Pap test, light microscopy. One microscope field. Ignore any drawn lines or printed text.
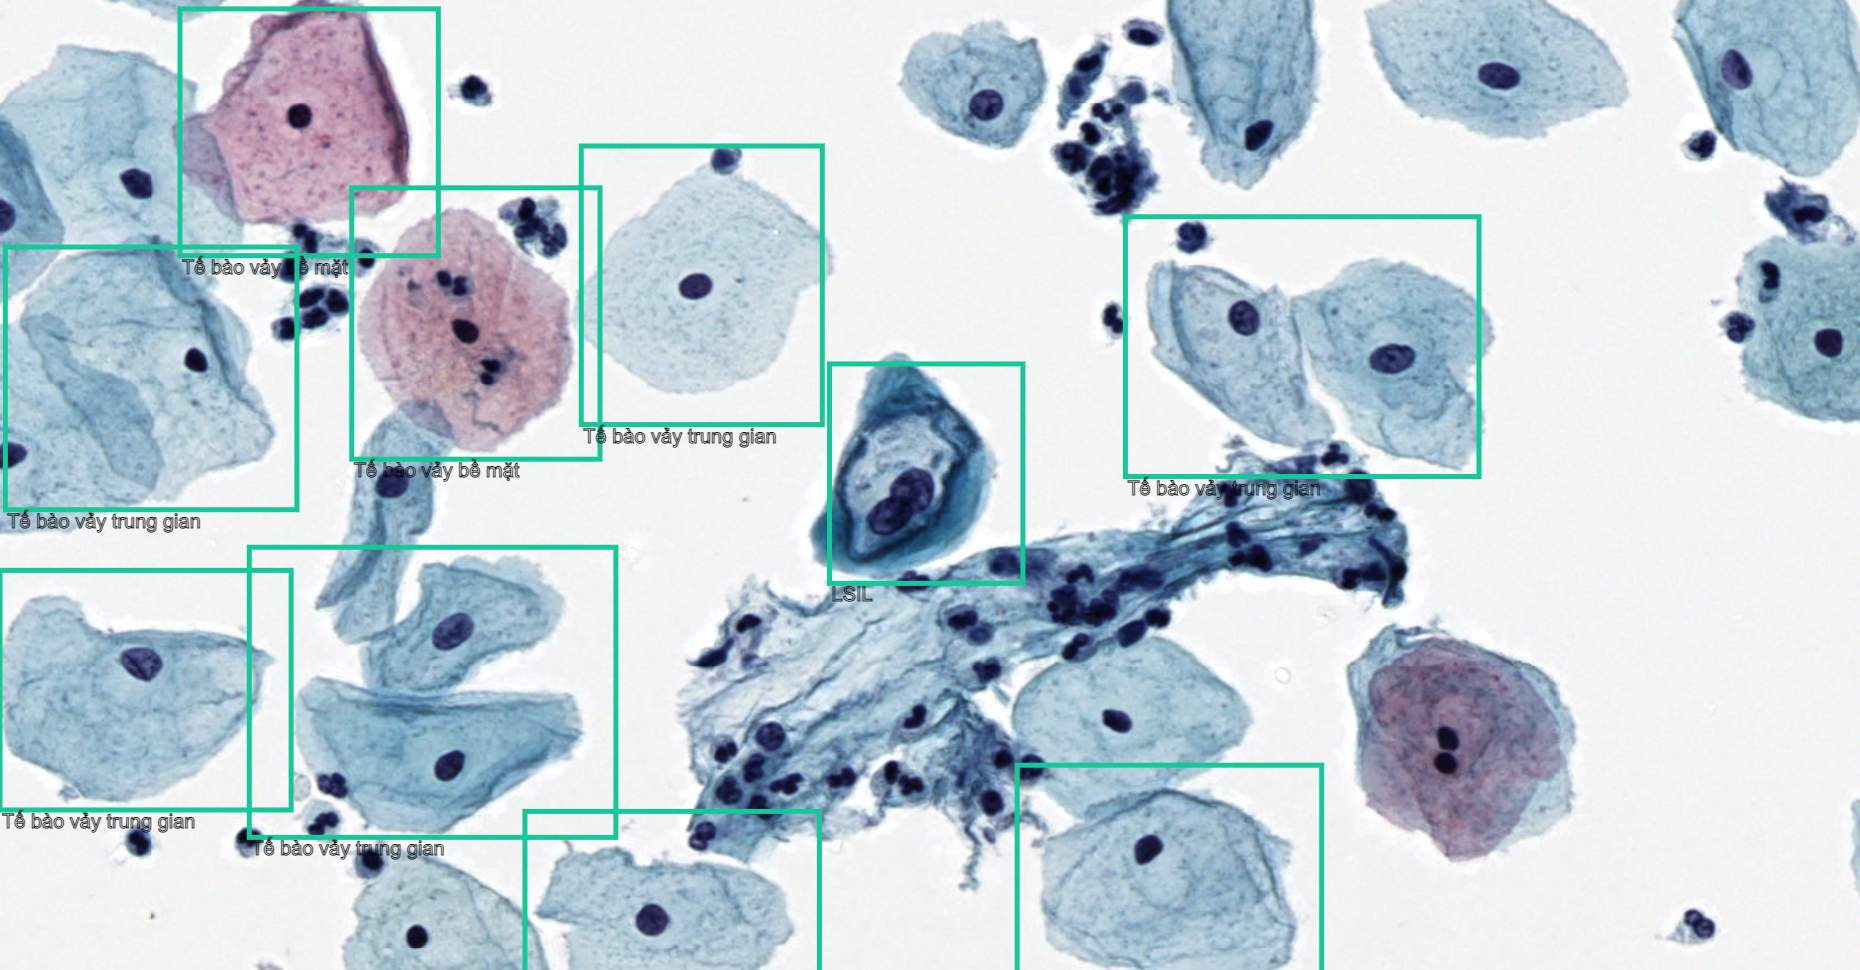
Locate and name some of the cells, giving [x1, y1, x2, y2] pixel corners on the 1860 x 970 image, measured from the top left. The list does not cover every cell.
1. Intermediate squamous cell(s): [0, 570, 291, 810]
2. Intermediate squamous cell(s): [5, 247, 297, 510]
3. Intermediate squamous cell(s): [249, 547, 616, 837]
4. Superficial squamous cell(s): [352, 188, 600, 459]
5. Intermediate squamous cell(s): [525, 811, 819, 970]
6. Intermediate squamous cell(s): [581, 146, 822, 425]
7. LSIL: [830, 364, 1023, 583]
8. Intermediate squamous cell(s): [873, 9, 1118, 211]
9. Intermediate squamous cell(s): [1017, 765, 1322, 970]
10. Intermediate squamous cell(s): [1125, 217, 1479, 477]
11. Intermediate squamous cell(s): [1156, 0, 1364, 199]
12. Intermediate squamous cell(s): [1364, 0, 1683, 192]